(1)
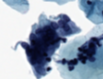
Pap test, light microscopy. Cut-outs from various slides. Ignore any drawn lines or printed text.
Interpretation: atypical glandular cells, favor neoplastic.
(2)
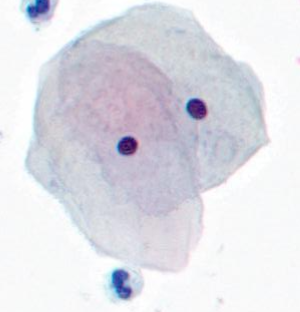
The finding here is superficial squamous cell(s).
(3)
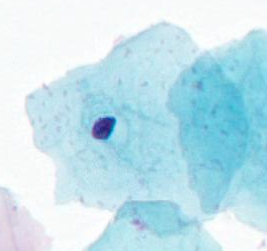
Interpretation: superficial squamous cell(s).
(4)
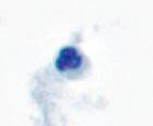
Polymorphonuclear neutrophil(s).
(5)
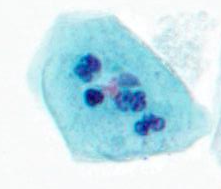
Read as intermediate squamous cell(s).
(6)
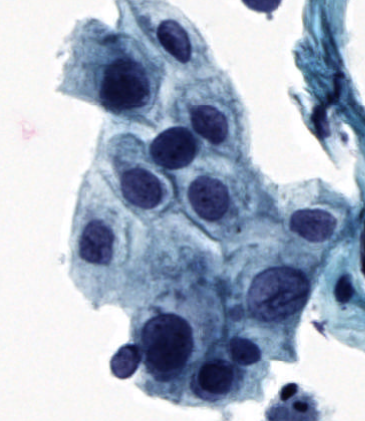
Low-grade squamous intraepithelial lesion (LSIL). Category: epithelial cell abnormality, squamous.
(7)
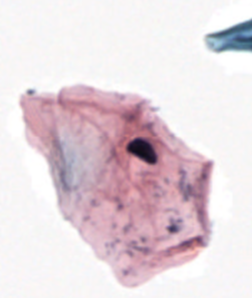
Superficial squamous cell(s).
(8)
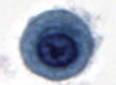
Read as parabasal cell(s).